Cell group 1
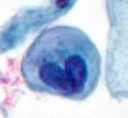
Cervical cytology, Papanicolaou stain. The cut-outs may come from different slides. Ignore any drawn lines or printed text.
Interpretation: atypical squamous cells, cannot exclude HSIL (ASC-H).
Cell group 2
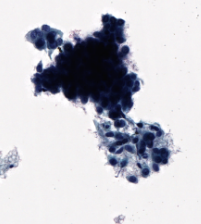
Seen here: basal cell(s) (category: normal cellular component).
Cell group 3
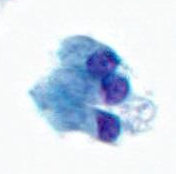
This shows endocervical glandular cell(s).
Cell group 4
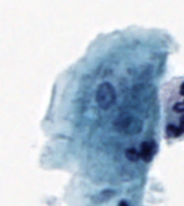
Read as intermediate squamous cell(s).